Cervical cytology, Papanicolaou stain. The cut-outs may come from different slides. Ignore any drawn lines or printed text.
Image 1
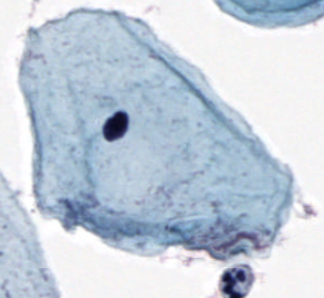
Finding: superficial squamous cell(s)
Category: normal cellular component
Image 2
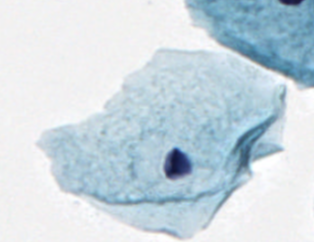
Finding: intermediate squamous cell(s)
Category: normal cellular component
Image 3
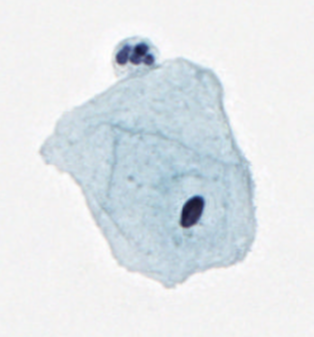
Finding: superficial squamous cell(s)
Category: normal cellular component
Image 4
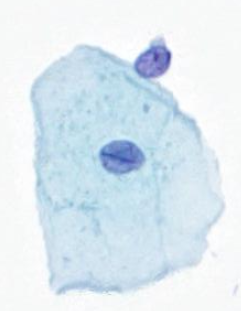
Finding: intermediate squamous cell(s)
Category: normal cellular component
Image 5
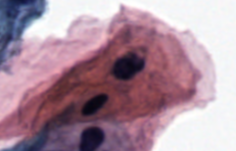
Finding: superficial squamous cell(s)
Category: normal cellular component